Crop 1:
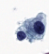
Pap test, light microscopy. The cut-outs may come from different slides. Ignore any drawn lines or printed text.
Seen here: low-grade squamous intraepithelial lesion (LSIL) (category: epithelial cell abnormality, squamous).
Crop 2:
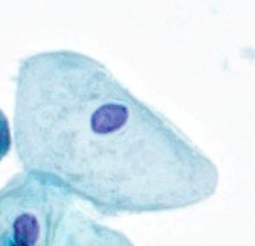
This shows intermediate squamous cell(s).
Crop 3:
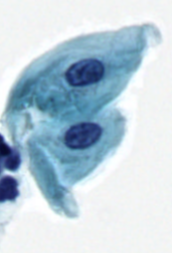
Read as intermediate squamous cell(s).
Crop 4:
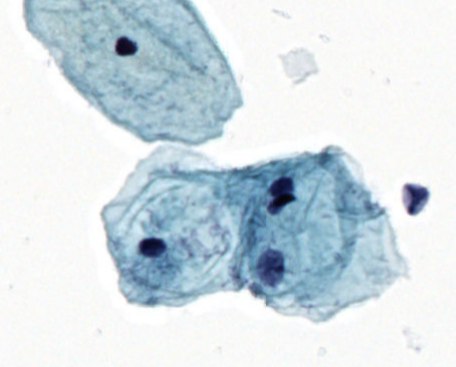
Interpretation: intermediate squamous cell(s).